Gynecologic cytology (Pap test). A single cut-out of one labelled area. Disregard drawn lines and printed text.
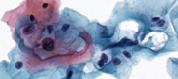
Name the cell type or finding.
The finding here is low-grade squamous intraepithelial lesion (LSIL).